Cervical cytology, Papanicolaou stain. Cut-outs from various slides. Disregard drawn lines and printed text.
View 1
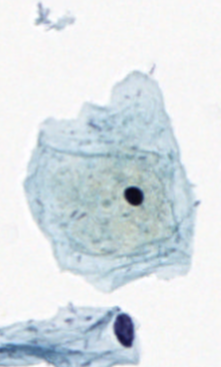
Finding: superficial squamous cell(s)
Category: normal cellular component
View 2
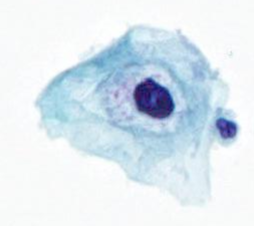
Finding: atypical squamous cells of undetermined significance (ASC-US)
Category: epithelial cell abnormality, squamous
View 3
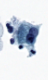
Finding: endocervical cell(s)
Category: normal cellular component
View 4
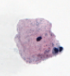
Finding: superficial squamous cell(s)
Category: normal cellular component
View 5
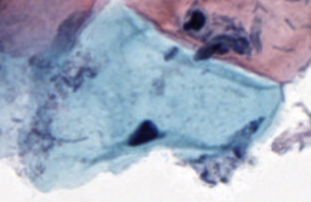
Finding: intermediate squamous cell(s)
Category: normal cellular component